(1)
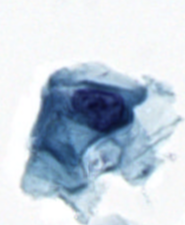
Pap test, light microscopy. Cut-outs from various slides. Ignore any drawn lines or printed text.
ASC-US.
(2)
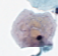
This shows superficial squamous cell(s).
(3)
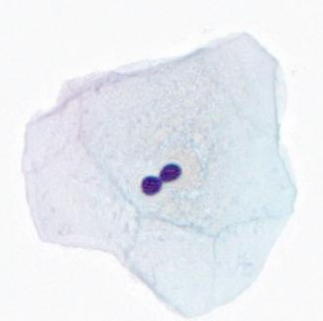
Read as superficial squamous cell(s).
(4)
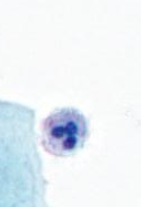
Polymorphonuclear neutrophil(s).
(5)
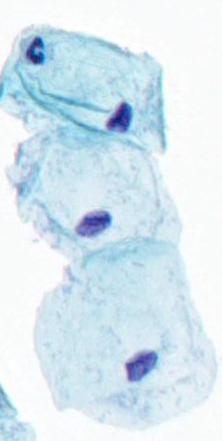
Interpretation: intermediate squamous cell(s).
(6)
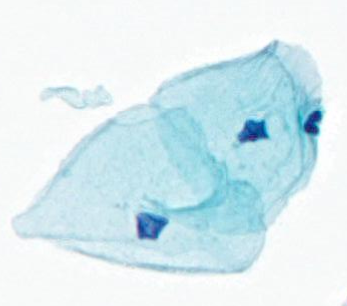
Interpretation: intermediate squamous cell(s).
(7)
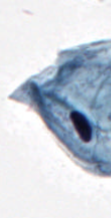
Interpretation: intermediate squamous cell(s).
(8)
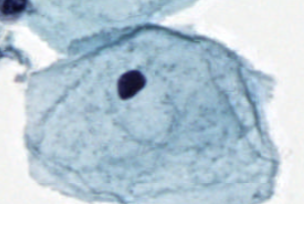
The finding here is intermediate squamous cell(s).